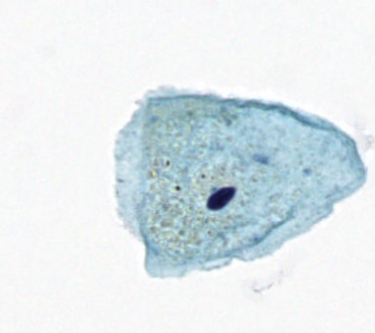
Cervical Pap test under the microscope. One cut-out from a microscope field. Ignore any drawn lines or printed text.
{"finding": "superficial squamous cell(s)", "category": "normal cellular component"}